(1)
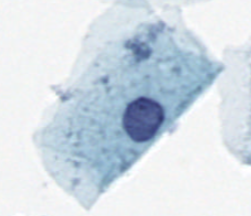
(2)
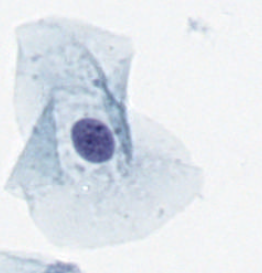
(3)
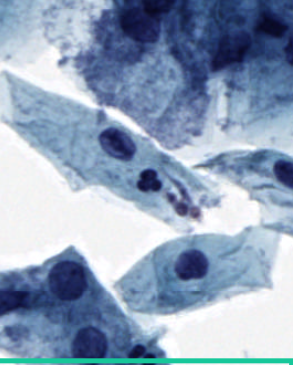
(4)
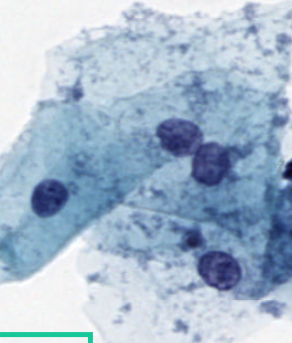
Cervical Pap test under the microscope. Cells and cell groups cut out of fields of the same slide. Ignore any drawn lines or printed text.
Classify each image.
Image 1: intermediate squamous cell(s)
Image 2: intermediate squamous cell(s)
Image 3: fungal organisms morphologically consistent with Candida spp.
Image 4: intermediate squamous cell(s)